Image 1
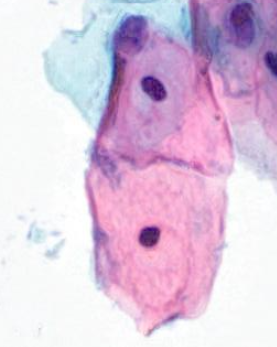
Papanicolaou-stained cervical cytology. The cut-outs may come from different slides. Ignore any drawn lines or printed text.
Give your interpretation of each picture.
Read as superficial squamous cell(s).
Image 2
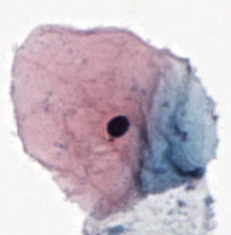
The finding here is superficial squamous cell(s).
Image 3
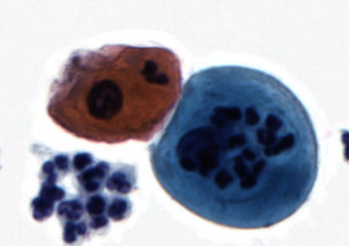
The finding here is ASC-US.
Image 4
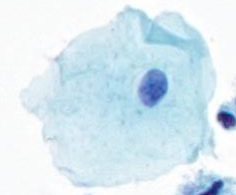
Intermediate squamous cell(s).
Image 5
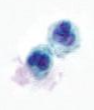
This shows neutrophil(s).